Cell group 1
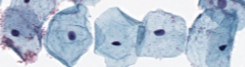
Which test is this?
Cervical cytology, Papanicolaou stain.
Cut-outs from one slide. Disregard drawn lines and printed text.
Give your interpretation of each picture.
Intermediate squamous cell(s).
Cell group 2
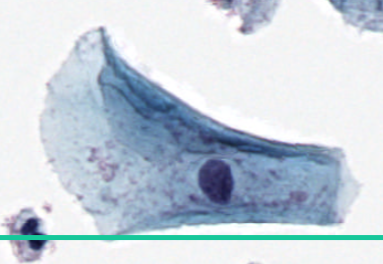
Read as intermediate squamous cell(s).
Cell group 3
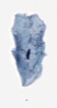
The finding here is intermediate squamous cell(s).